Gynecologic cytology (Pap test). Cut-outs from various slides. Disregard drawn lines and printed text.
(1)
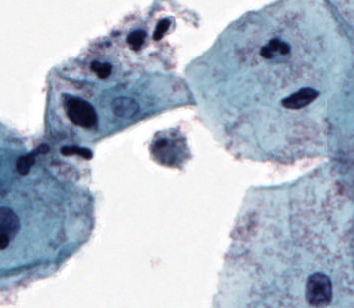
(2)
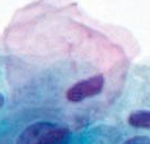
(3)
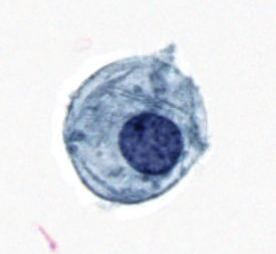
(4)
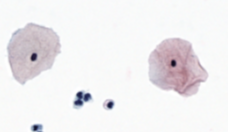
Image 1: Trichomonas vaginalis
Image 2: superficial squamous cell(s)
Image 3: parabasal cell(s)
Image 4: superficial squamous cell(s)